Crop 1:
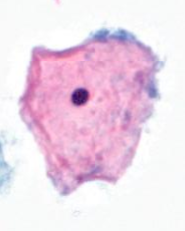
Papanicolaou-stained cervical cytology.
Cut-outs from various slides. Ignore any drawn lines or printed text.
This shows superficial squamous cell(s).
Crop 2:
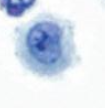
Seen here: squamous metaplasia (category: non-neoplastic finding).
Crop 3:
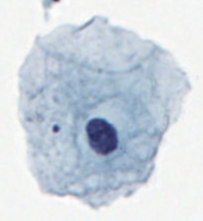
Interpretation: squamous cell(s) with repair.